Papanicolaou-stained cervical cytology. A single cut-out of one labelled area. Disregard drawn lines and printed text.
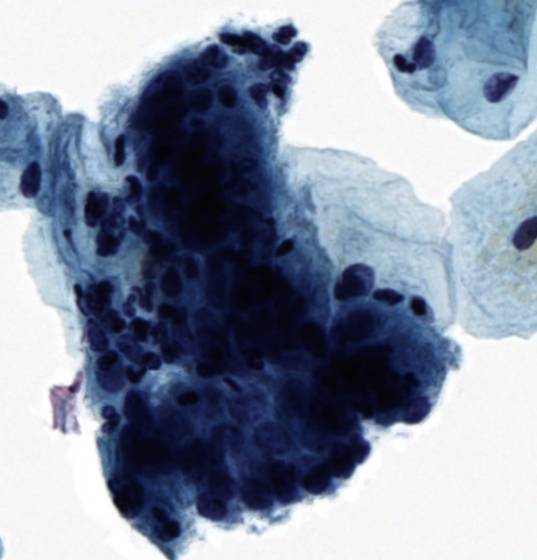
Finding: endocervical glandular cell(s)
Category: normal cellular component